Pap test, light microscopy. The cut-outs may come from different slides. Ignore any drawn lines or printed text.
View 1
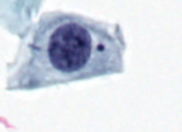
Finding: ASC-US
Category: epithelial cell abnormality, squamous
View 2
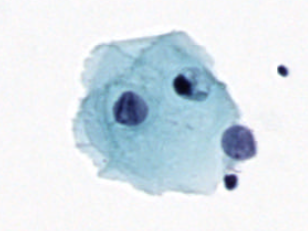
Finding: intermediate squamous cell(s)
Category: normal cellular component
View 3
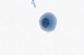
Finding: parabasal cell(s)
Category: normal cellular component
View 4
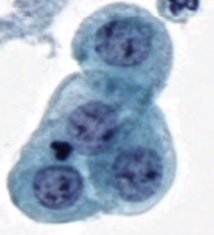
Finding: basal cell(s)
Category: normal cellular component
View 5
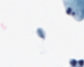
Finding: Trichomonas vaginalis
Category: organism
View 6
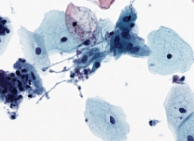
Finding: superficial squamous cell(s)
Category: normal cellular component